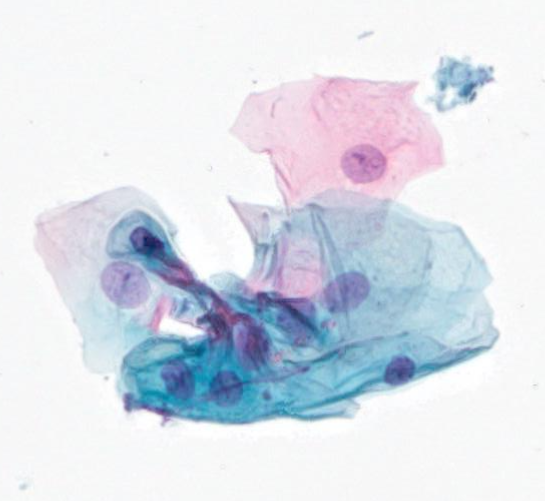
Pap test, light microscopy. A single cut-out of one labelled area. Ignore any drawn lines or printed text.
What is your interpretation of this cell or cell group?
Read as squamous cell(s) with repair.